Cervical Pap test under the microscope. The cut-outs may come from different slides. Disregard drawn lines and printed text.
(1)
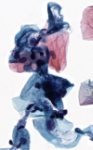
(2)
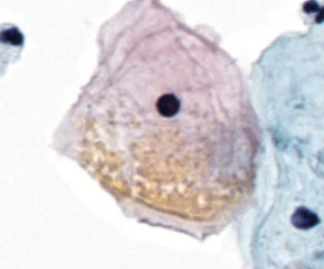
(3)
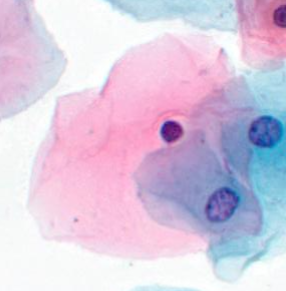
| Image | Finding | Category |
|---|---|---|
| 1 | LSIL | epithelial cell abnormality, squamous |
| 2 | superficial squamous cell(s) | normal cellular component |
| 3 | superficial squamous cell(s) | normal cellular component |